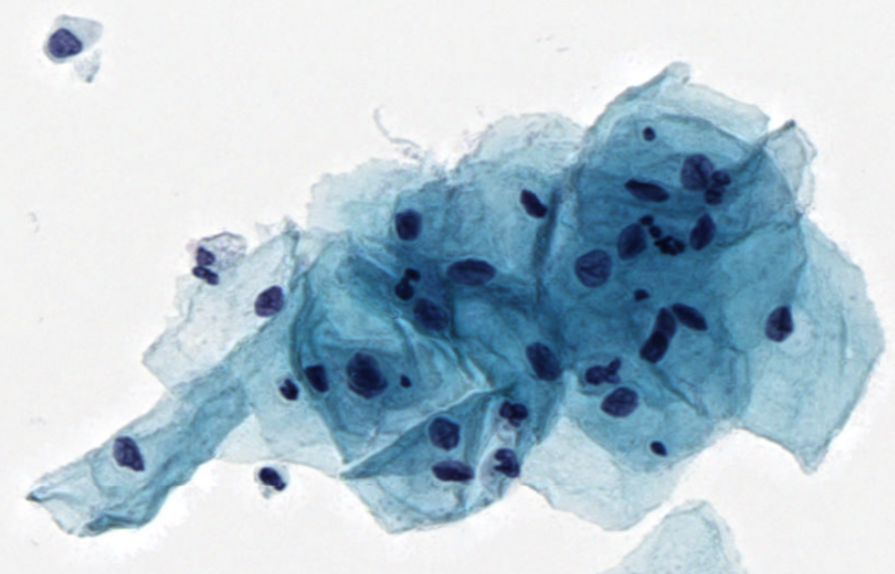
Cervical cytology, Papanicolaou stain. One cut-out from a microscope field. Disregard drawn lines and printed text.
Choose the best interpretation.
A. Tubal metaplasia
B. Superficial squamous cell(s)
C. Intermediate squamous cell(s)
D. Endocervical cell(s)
C. Intermediate squamous cell(s)